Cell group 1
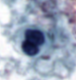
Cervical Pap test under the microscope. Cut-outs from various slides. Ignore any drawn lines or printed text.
{"finding": "neutrophil(s)"}
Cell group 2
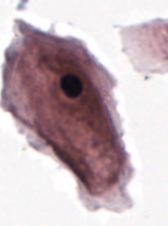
{"finding": "superficial squamous cell(s)", "category": "normal cellular component"}
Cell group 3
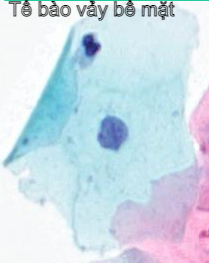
{"finding": "intermediate squamous cell(s)", "category": "normal cellular component"}
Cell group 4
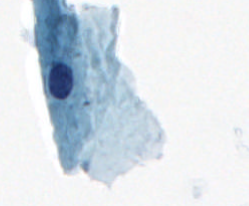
{"finding": "intermediate squamous cell(s)", "category": "normal cellular component"}